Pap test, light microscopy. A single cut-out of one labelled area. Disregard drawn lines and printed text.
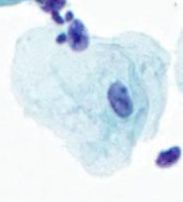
Finding: intermediate squamous cell(s)
Category: normal cellular component